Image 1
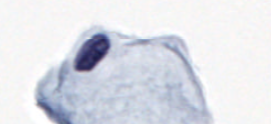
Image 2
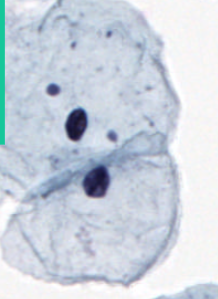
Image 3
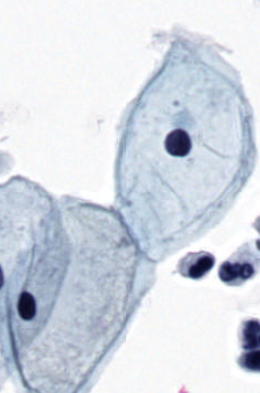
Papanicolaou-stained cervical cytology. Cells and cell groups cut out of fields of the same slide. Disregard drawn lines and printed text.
Image 1: intermediate squamous cell(s)
Image 2: intermediate squamous cell(s)
Image 3: superficial squamous cell(s)